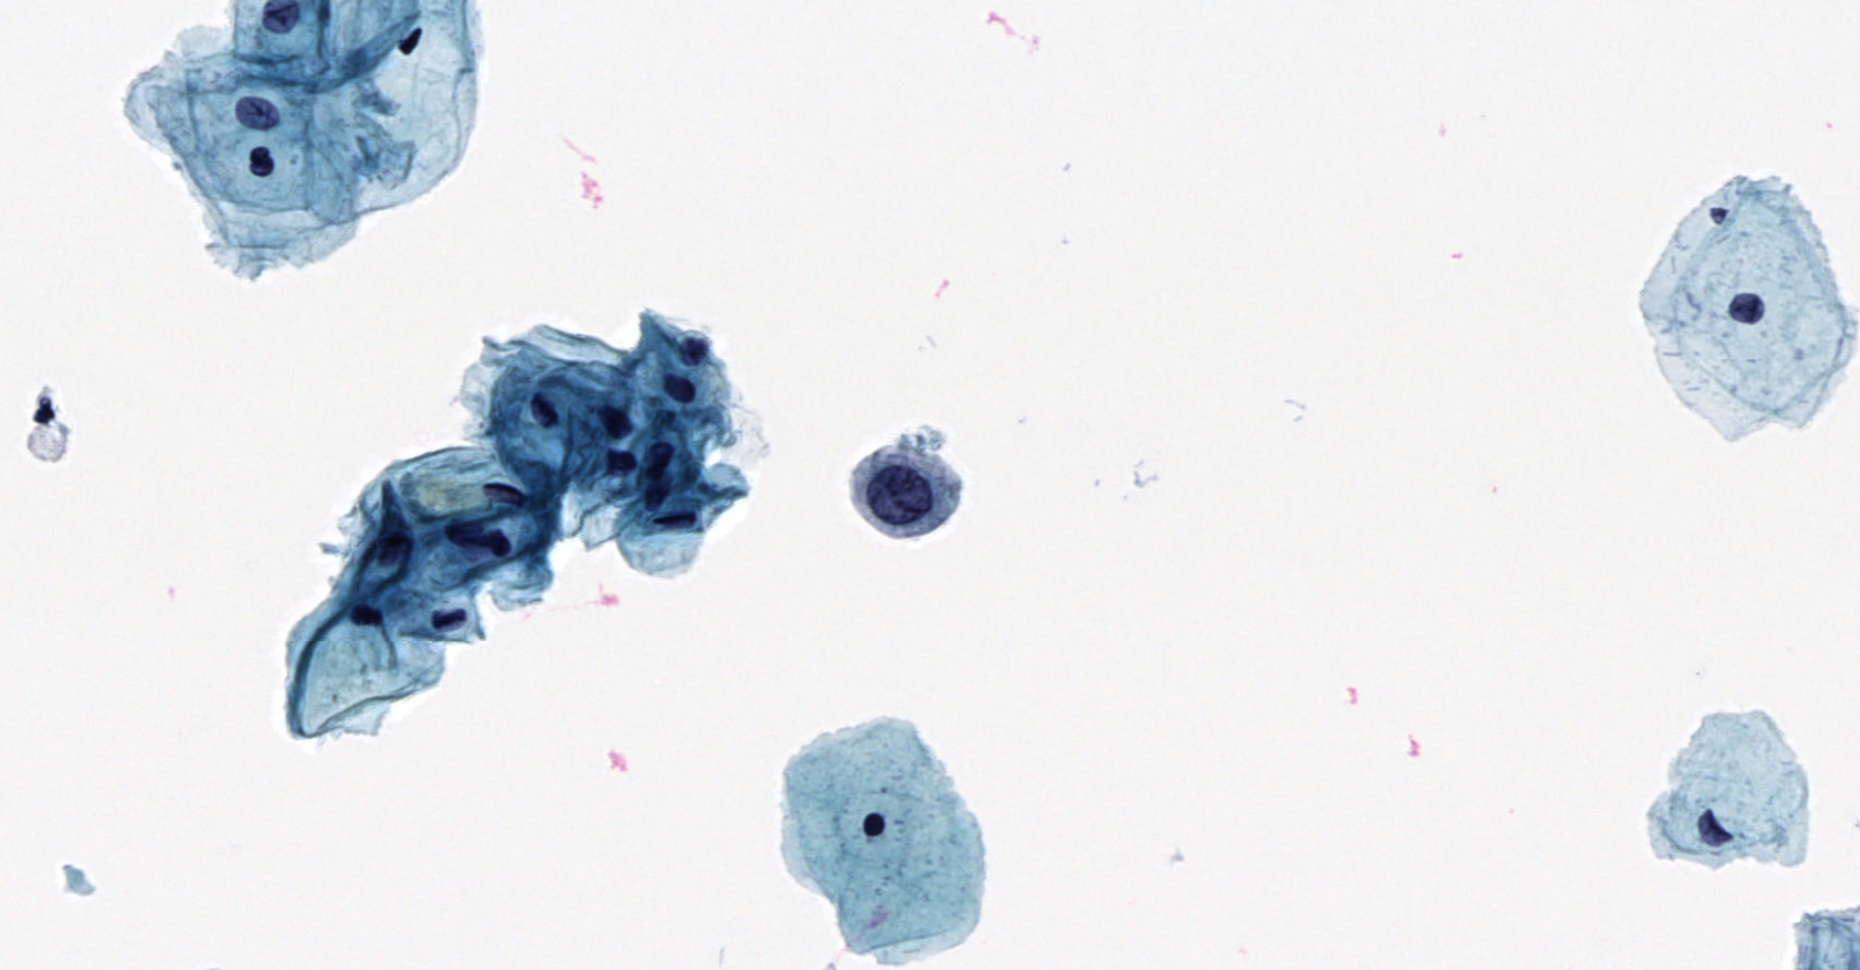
Gynecologic cytology (Pap test).
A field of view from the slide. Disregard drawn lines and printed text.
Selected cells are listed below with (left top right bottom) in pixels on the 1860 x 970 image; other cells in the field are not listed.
1. Intermediate squamous cell(s): (262 311 734 711)
2. Superficial squamous cell(s): (745 665 1012 970)
3. Atypical squamous cells, cannot exclude HSIL (ASC-H): (837 407 975 567)
4. Intermediate squamous cell(s): (1578 139 1860 486)
5. Intermediate squamous cell(s): (1584 681 1860 917)